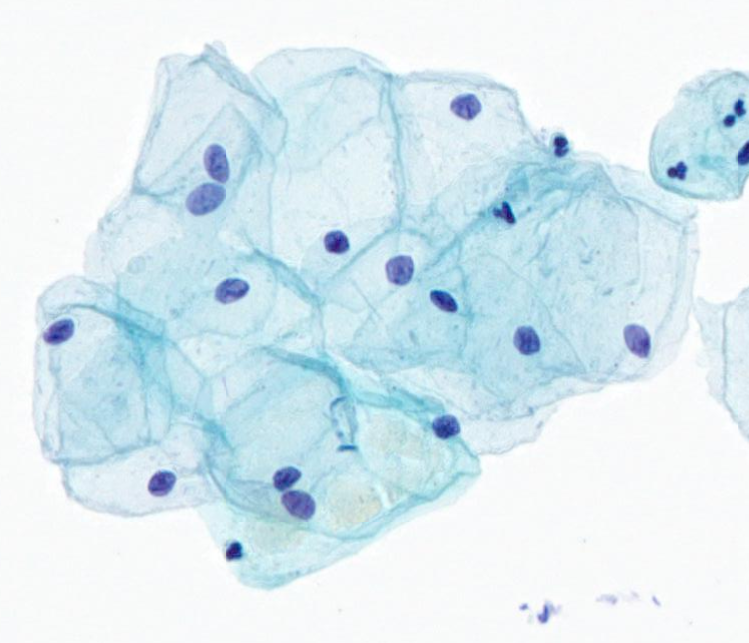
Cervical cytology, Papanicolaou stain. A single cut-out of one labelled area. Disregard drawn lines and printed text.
The finding here is intermediate squamous cell(s).